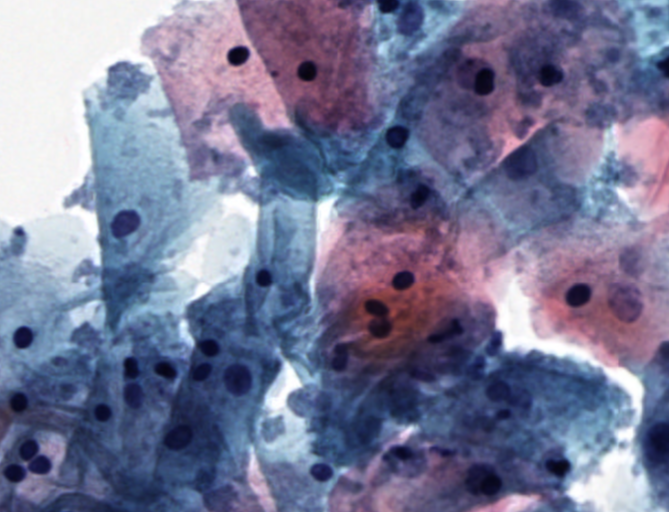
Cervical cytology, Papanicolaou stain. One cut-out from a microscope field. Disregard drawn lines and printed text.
Interpretation: Gardnerella vaginalis (shift in flora suggestive of bacterial vaginosis).